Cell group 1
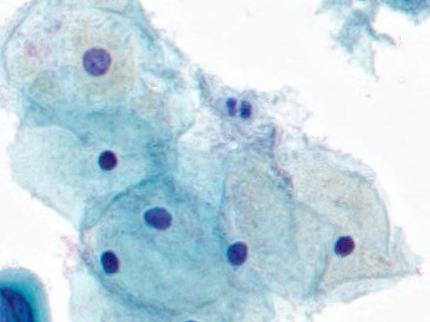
Gynecologic cytology (Pap test).
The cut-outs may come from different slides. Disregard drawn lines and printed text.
{"finding": "intermediate squamous cell(s)", "category": "normal cellular component"}
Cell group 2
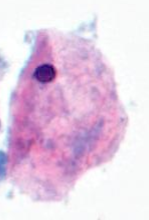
{"finding": "superficial squamous cell(s)", "category": "normal cellular component"}
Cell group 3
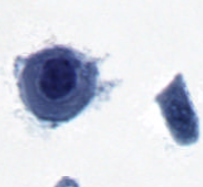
{"finding": "parabasal cell(s)", "category": "normal cellular component"}
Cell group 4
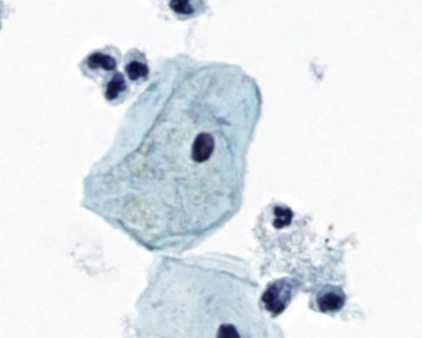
{"finding": "intermediate squamous cell(s)", "category": "normal cellular component"}
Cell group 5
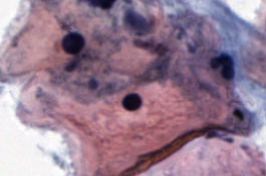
{"finding": "superficial squamous cell(s)", "category": "normal cellular component"}
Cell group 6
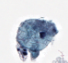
{"finding": "Gardnerella vaginalis", "category": "organism"}
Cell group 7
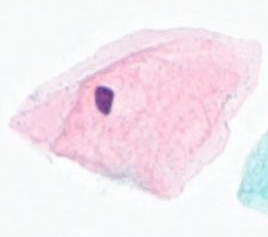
{"finding": "superficial squamous cell(s)", "category": "normal cellular component"}
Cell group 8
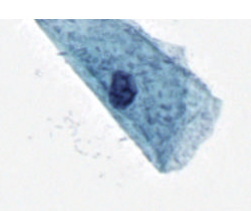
{"finding": "intermediate squamous cell(s)", "category": "normal cellular component"}